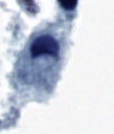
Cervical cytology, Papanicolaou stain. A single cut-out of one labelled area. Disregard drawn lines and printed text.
Endocervical cell(s). Category: normal cellular component.